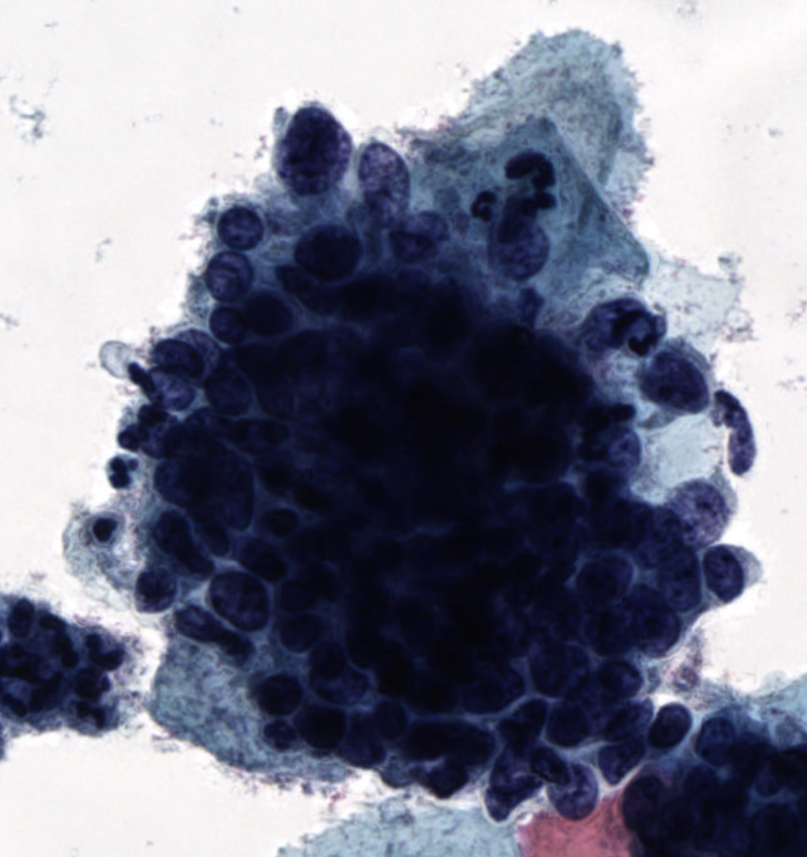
Cervical Pap test under the microscope.
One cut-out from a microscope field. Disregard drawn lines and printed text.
This shows adenocarcinoma in situ.